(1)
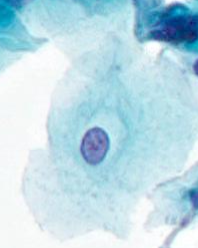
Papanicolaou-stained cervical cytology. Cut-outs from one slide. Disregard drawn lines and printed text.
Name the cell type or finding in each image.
The finding here is squamous cell(s) with a perinuclear halo.
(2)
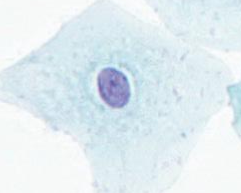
Interpretation: intermediate squamous cell(s).
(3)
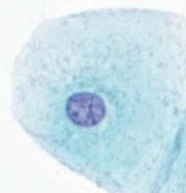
Seen here: intermediate squamous cell(s) (category: normal cellular component).
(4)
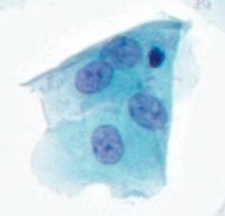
Squamous metaplasia.
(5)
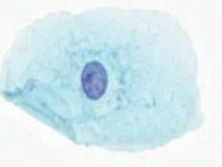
Read as intermediate squamous cell(s).
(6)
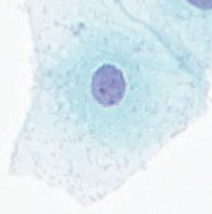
Seen here: intermediate squamous cell(s) (category: normal cellular component).
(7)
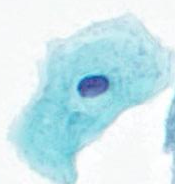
The finding here is intermediate squamous cell(s).
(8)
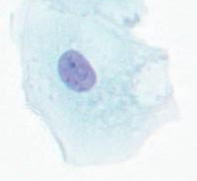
The finding here is intermediate squamous cell(s).